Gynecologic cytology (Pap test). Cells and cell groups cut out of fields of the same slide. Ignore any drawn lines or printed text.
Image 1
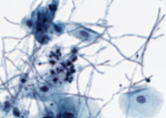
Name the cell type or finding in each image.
Read as fungal organisms morphologically consistent with Candida spp.
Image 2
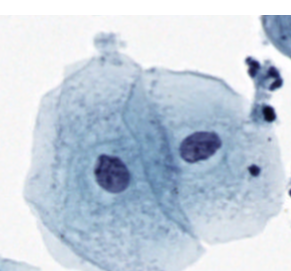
Interpretation: intermediate squamous cell(s).
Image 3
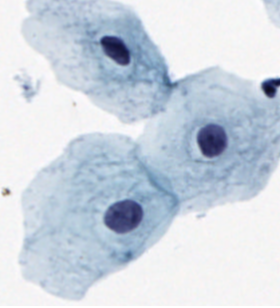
This shows intermediate squamous cell(s).
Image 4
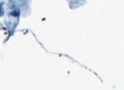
Fungal organisms morphologically consistent with Candida spp.
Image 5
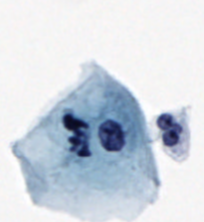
Intermediate squamous cell(s).
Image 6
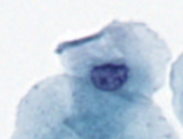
Seen here: intermediate squamous cell(s) (category: normal cellular component).
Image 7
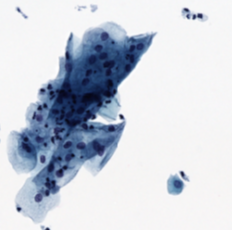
Read as intermediate squamous cell(s).
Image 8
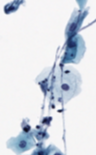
Seen here: fungal organisms morphologically consistent with Candida spp. (category: organism).